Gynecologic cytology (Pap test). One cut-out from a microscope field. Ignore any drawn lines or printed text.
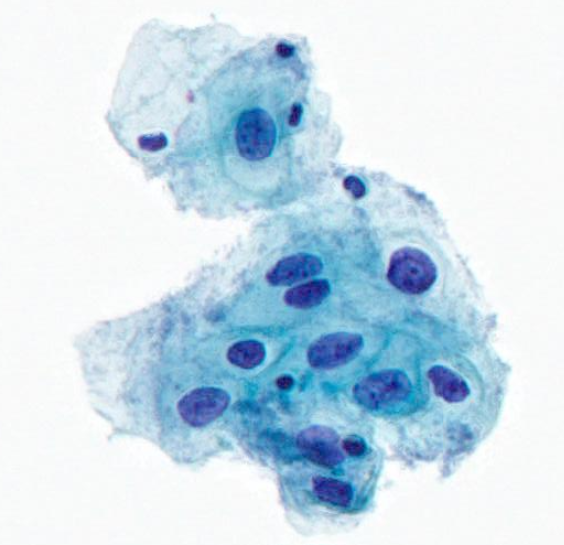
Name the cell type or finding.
Read as LSIL.